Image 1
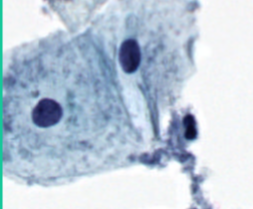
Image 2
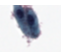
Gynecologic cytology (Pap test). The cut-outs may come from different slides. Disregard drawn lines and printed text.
Image 1: intermediate squamous cell(s)
Image 2: squamous metaplasia